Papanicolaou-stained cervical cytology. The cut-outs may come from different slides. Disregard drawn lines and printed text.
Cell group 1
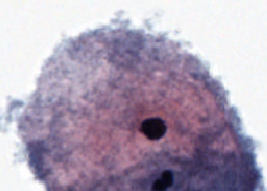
The finding here is Gardnerella vaginalis (shift in flora suggestive of bacterial vaginosis).
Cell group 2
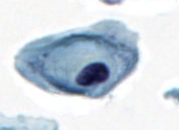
This shows atypical squamous cells of undetermined significance (ASC-US).
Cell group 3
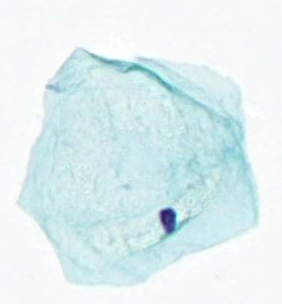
Seen here: superficial squamous cell(s) (category: normal cellular component).
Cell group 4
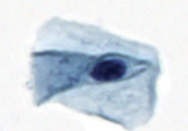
Interpretation: superficial squamous cell(s).
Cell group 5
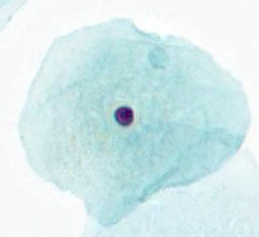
Seen here: superficial squamous cell(s) (category: normal cellular component).
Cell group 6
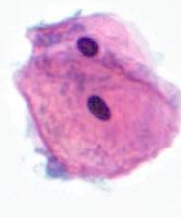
Seen here: superficial squamous cell(s) (category: normal cellular component).